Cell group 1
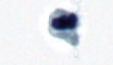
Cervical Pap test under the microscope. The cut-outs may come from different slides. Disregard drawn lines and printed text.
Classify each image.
The finding here is polymorphonuclear neutrophil(s).
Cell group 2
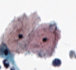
The finding here is superficial squamous cell(s).
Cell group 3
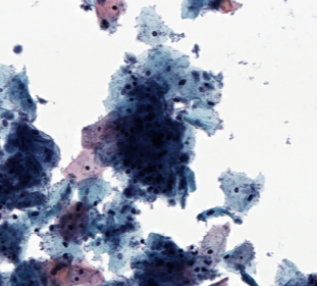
Interpretation: Gardnerella vaginalis.
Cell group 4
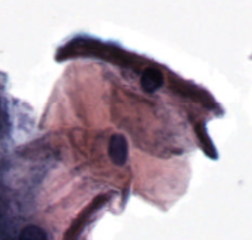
Seen here: superficial squamous cell(s) (category: normal cellular component).
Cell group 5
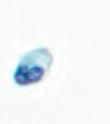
This shows polymorphonuclear neutrophil(s).
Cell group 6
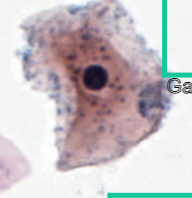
Gardnerella vaginalis. Category: organism.
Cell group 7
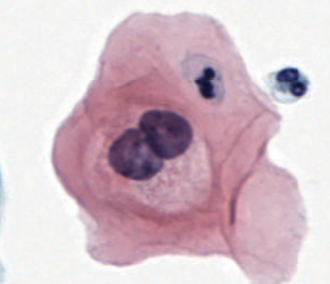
Low-grade squamous intraepithelial lesion (LSIL).
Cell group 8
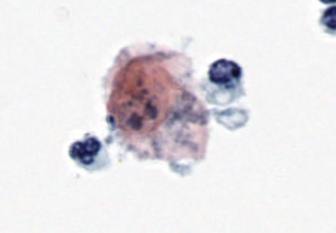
Superficial squamous cell(s).